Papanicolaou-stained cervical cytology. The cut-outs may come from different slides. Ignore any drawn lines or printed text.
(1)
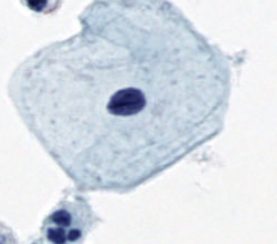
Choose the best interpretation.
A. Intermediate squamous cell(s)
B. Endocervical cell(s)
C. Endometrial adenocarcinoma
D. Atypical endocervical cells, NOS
A. Intermediate squamous cell(s)
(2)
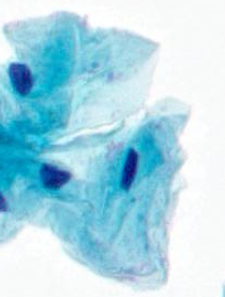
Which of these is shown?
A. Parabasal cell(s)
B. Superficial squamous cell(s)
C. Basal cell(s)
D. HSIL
B. Superficial squamous cell(s)
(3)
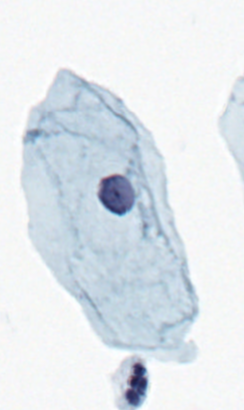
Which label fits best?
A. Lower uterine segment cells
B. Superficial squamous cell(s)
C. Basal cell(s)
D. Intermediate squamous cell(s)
D. Intermediate squamous cell(s)